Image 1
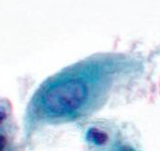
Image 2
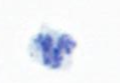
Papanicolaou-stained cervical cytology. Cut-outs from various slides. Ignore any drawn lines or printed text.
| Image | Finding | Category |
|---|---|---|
| 1 | squamous metaplasia | non-neoplastic finding |
| 2 | neutrophil(s) | - |